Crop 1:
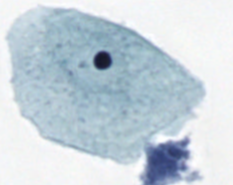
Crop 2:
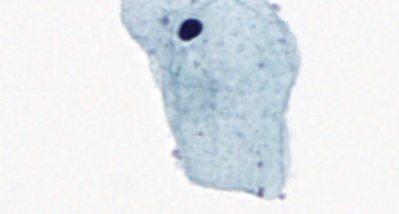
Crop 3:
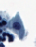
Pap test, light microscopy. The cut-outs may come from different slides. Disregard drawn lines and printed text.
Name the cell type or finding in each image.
Crop 1: superficial squamous cell(s)
Crop 2: superficial squamous cell(s)
Crop 3: LSIL